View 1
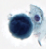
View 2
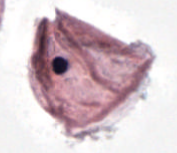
Cervical Pap test under the microscope.
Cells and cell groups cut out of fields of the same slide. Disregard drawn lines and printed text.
View 1: cell(s) infected with herpes simplex virus (HSV)
View 2: superficial squamous cell(s)